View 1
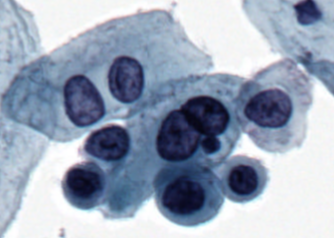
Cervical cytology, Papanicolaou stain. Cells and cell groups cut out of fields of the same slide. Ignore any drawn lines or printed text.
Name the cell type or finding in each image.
The finding here is atypical squamous cells, cannot exclude HSIL (ASC-H).
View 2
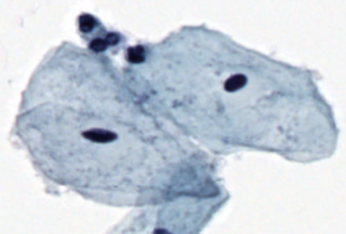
Read as superficial squamous cell(s).
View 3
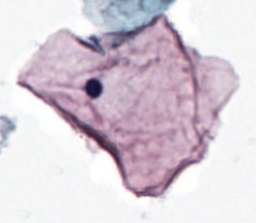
The finding here is superficial squamous cell(s).
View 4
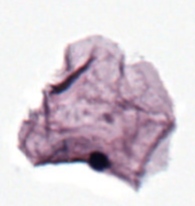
Seen here: superficial squamous cell(s) (category: normal cellular component).